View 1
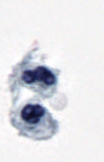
Cervical cytology, Papanicolaou stain.
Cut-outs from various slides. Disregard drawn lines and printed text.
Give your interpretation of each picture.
This shows polymorphonuclear neutrophil(s).
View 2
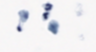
Interpretation: Trichomonas vaginalis.
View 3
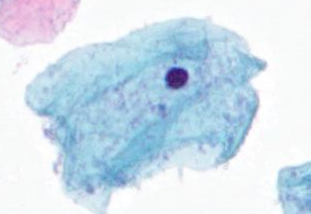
The finding here is superficial squamous cell(s).
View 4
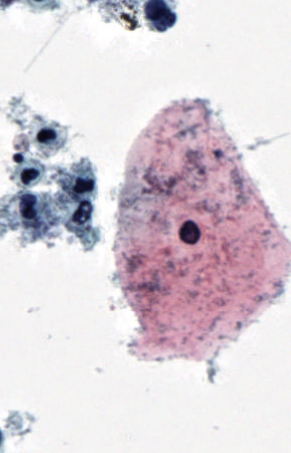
Seen here: superficial squamous cell(s) (category: normal cellular component).
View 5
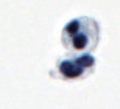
Polymorphonuclear neutrophil(s).